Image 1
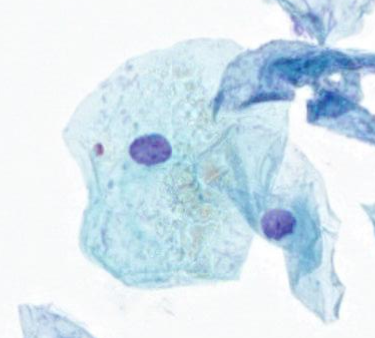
Papanicolaou-stained cervical cytology.
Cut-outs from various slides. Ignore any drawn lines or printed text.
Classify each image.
This shows low-grade squamous intraepithelial lesion (LSIL).
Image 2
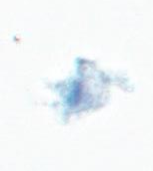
The finding here is Trichomonas vaginalis.
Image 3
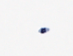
Interpretation: neutrophil(s).
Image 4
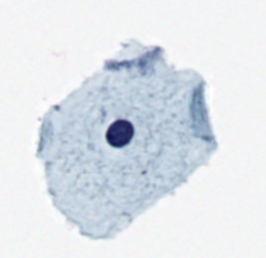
Read as superficial squamous cell(s).
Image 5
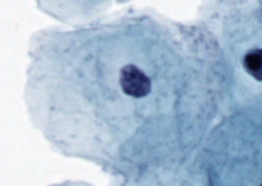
Seen here: intermediate squamous cell(s) (category: normal cellular component).
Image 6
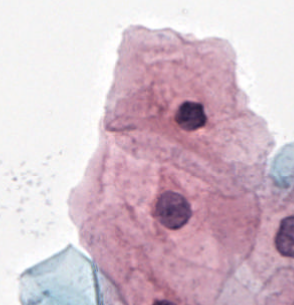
Superficial squamous cell(s).